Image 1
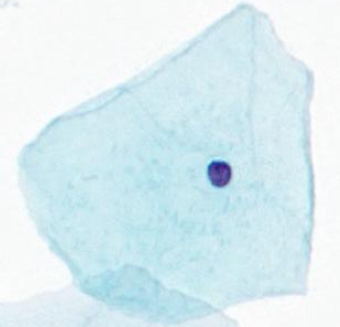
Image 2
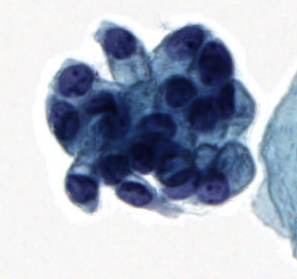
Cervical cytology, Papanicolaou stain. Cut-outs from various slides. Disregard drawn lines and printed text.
Image 1: superficial squamous cell(s)
Image 2: endocervical cell(s)